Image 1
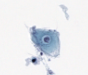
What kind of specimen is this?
Gynecologic cytology (Pap test).
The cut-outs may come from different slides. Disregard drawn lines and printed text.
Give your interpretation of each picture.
The finding here is squamous cell(s) with a perinuclear halo.
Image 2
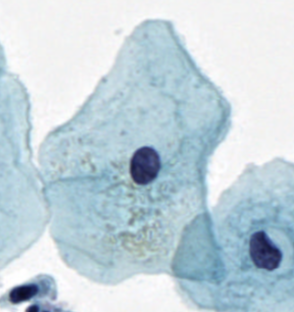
Seen here: intermediate squamous cell(s) (category: normal cellular component).
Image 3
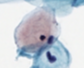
The finding here is superficial squamous cell(s).
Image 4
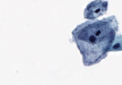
Interpretation: shift in flora suggestive of bacterial vaginosis.
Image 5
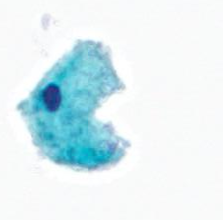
The finding here is superficial squamous cell(s).